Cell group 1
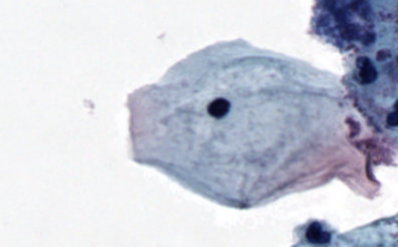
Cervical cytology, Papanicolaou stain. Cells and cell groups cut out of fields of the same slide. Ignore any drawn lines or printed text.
{"finding": "superficial squamous cell(s)", "category": "normal cellular component"}
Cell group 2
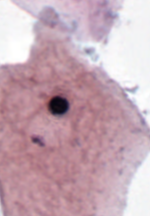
{"finding": "superficial squamous cell(s)", "category": "normal cellular component"}
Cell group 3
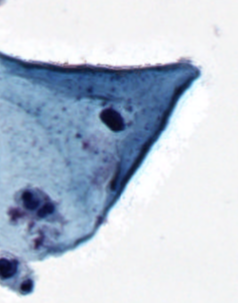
{"finding": "superficial squamous cell(s)", "category": "normal cellular component"}
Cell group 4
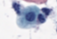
{"finding": "squamous metaplasia", "category": "non-neoplastic finding"}